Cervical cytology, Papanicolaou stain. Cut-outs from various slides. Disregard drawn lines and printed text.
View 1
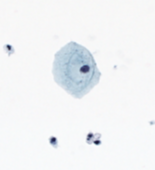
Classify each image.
The finding here is intermediate squamous cell(s).
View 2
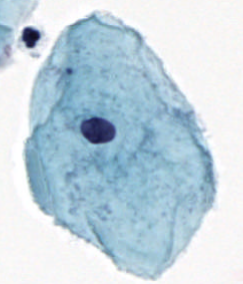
Seen here: intermediate squamous cell(s) (category: normal cellular component).
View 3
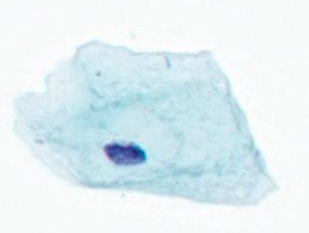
Seen here: superficial squamous cell(s) (category: normal cellular component).
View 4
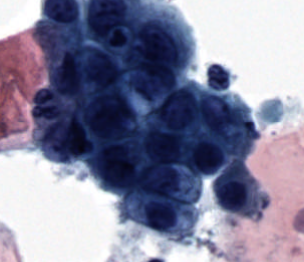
Endocervical cell(s). Category: normal cellular component.
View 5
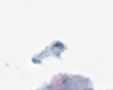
Interpretation: Trichomonas vaginalis.